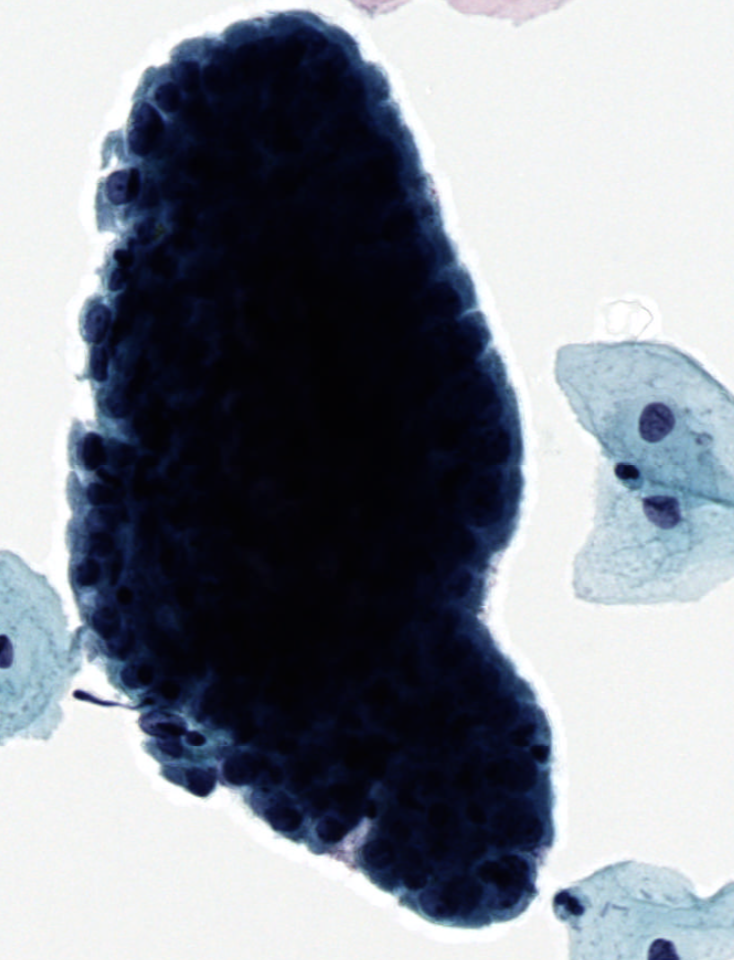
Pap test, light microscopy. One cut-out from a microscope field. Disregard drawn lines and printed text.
{"finding": "endometrial cells"}